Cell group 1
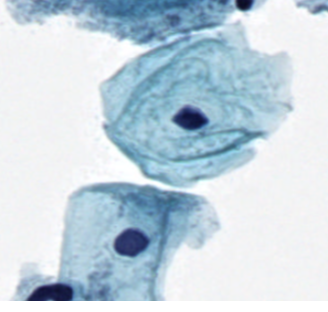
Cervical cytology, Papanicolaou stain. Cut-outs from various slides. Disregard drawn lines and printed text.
Interpretation: intermediate squamous cell(s).
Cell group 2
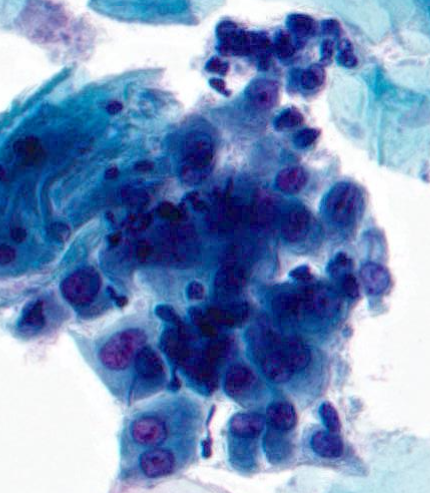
Endocervical cell(s). Category: normal cellular component.
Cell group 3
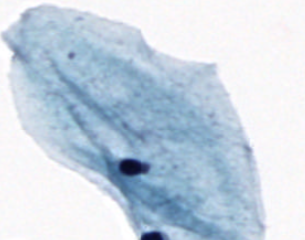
Superficial squamous cell(s).
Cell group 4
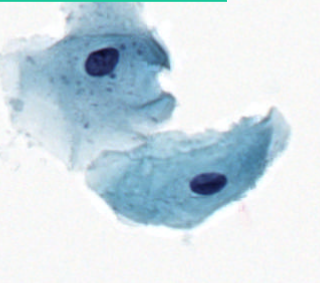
Intermediate squamous cell(s). Category: normal cellular component.
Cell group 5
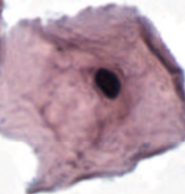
Seen here: superficial squamous cell(s) (category: normal cellular component).
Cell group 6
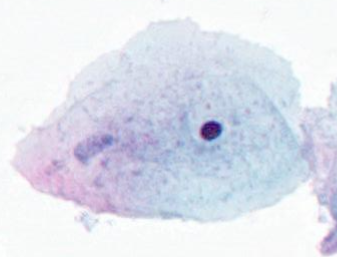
The finding here is superficial squamous cell(s).